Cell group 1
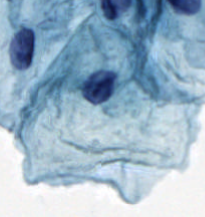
Papanicolaou-stained cervical cytology.
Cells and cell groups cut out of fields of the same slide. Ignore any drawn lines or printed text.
Intermediate squamous cell(s). Category: normal cellular component.
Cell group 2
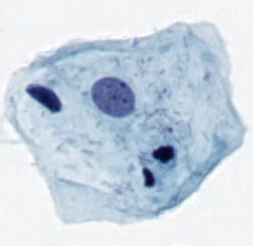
Intermediate squamous cell(s).
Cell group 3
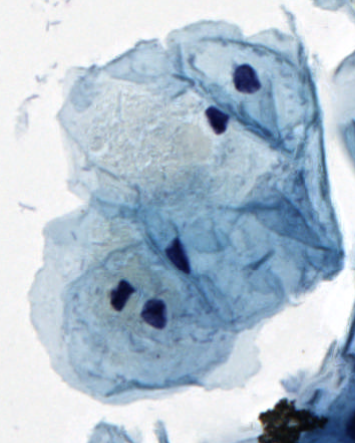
Intermediate squamous cell(s). Category: normal cellular component.
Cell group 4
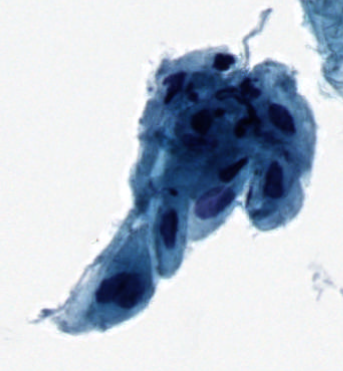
Read as squamous metaplasia.
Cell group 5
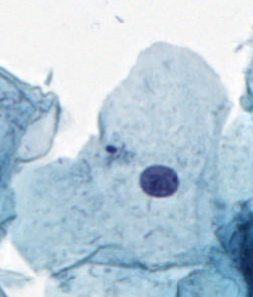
Interpretation: intermediate squamous cell(s).